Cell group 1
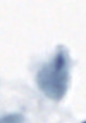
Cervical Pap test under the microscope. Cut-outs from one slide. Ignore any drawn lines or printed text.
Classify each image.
Seen here: Trichomonas vaginalis (category: organism).
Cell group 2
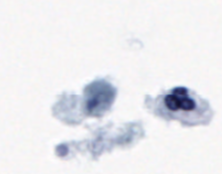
Trichomonas vaginalis.